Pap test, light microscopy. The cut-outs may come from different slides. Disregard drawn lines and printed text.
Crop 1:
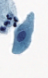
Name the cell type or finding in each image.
The finding here is intermediate squamous cell(s).
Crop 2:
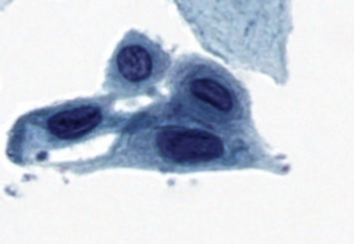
The finding here is squamous metaplasia.
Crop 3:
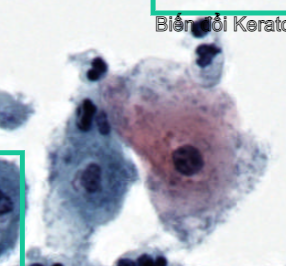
This shows shift in flora suggestive of bacterial vaginosis.
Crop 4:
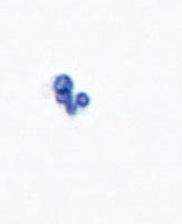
Polymorphonuclear neutrophil(s).
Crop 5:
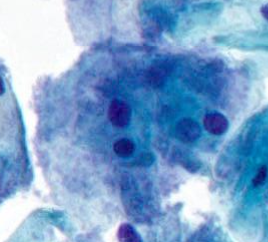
The finding here is shift in flora suggestive of bacterial vaginosis.
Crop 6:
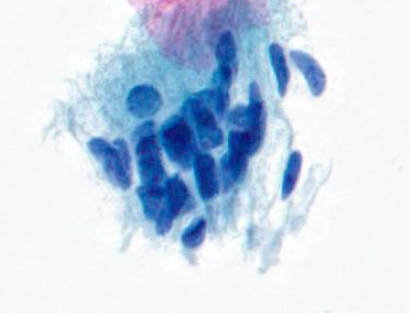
Interpretation: endocervical glandular cell(s).